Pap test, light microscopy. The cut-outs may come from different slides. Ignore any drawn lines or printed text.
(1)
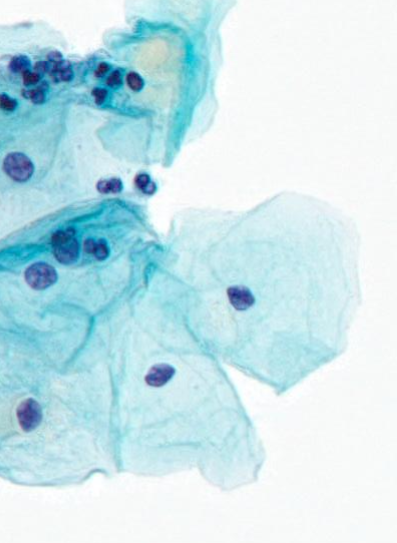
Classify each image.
Interpretation: intermediate squamous cell(s).
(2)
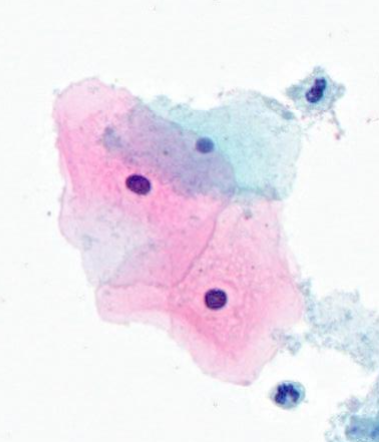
Superficial squamous cell(s). Category: normal cellular component.
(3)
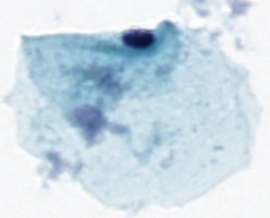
Superficial squamous cell(s).
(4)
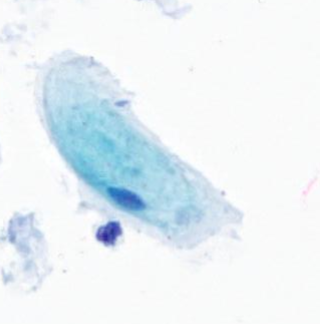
Superficial squamous cell(s).
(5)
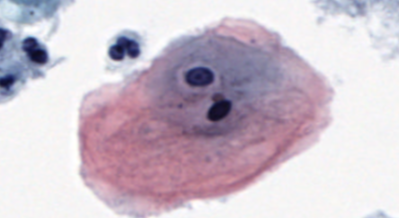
This shows superficial squamous cell(s).
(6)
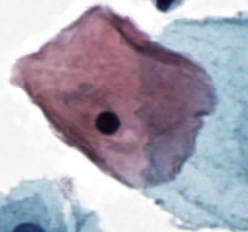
The finding here is superficial squamous cell(s).